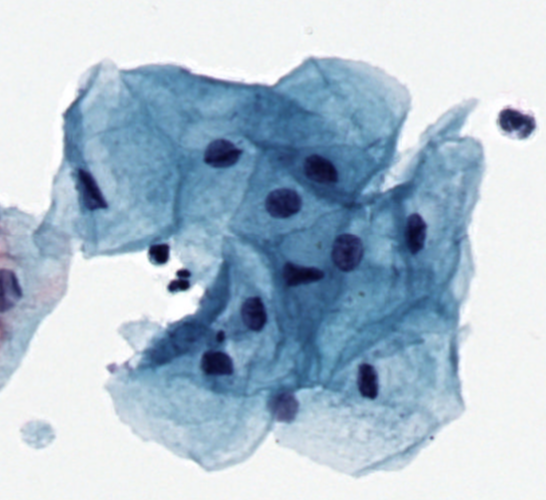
Papanicolaou-stained cervical cytology.
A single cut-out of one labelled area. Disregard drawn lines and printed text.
Read as intermediate squamous cell(s).